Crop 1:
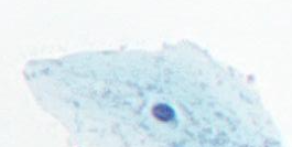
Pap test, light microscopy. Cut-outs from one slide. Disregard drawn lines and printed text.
Finding: superficial squamous cell(s)
Category: normal cellular component
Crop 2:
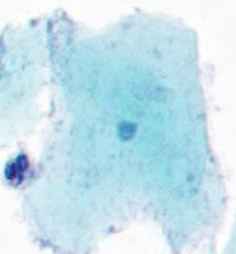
Finding: superficial squamous cell(s)
Category: normal cellular component
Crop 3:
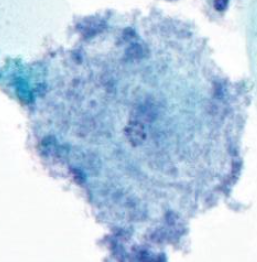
Finding: Gardnerella vaginalis (shift in flora suggestive of bacterial vaginosis)
Category: organism
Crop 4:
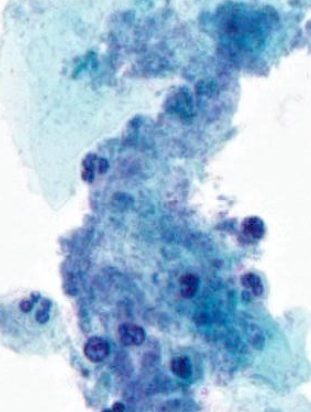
Finding: Gardnerella vaginalis (shift in flora suggestive of bacterial vaginosis)
Category: organism
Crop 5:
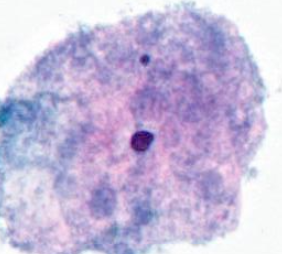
Finding: Gardnerella vaginalis (shift in flora suggestive of bacterial vaginosis)
Category: organism